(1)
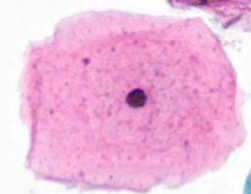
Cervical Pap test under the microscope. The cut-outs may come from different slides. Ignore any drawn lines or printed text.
Finding: superficial squamous cell(s)
Category: normal cellular component
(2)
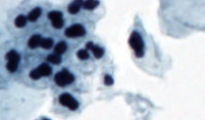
Finding: polymorphonuclear neutrophil(s)
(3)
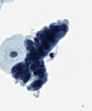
Finding: endocervical cell(s)
Category: normal cellular component